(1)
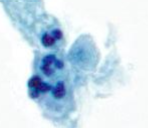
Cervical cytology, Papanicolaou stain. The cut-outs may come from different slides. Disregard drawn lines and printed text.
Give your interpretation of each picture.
Interpretation: polymorphonuclear neutrophil(s).
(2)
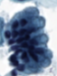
Endocervical glandular cell(s). Category: normal cellular component.
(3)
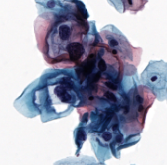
Read as low-grade squamous intraepithelial lesion (LSIL).
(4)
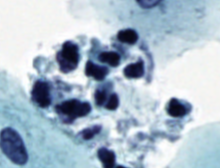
Interpretation: polymorphonuclear neutrophil(s).
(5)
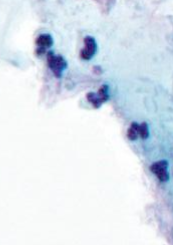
Read as polymorphonuclear neutrophil(s).